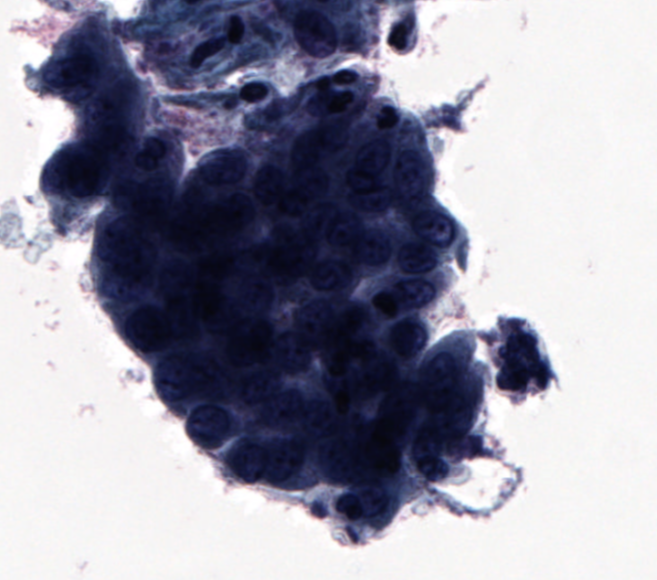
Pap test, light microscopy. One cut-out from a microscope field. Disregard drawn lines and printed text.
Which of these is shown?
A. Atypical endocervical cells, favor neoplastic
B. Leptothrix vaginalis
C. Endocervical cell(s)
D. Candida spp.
C. Endocervical cell(s)